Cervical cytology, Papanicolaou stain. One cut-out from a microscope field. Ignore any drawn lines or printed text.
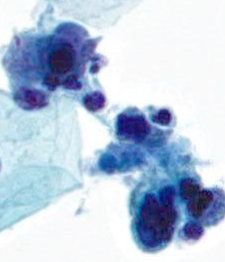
Interpretation: HSIL.